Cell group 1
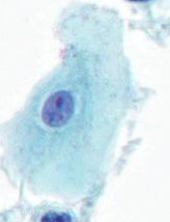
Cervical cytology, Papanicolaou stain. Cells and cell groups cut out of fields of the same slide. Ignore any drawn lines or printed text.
The finding here is intermediate squamous cell(s).
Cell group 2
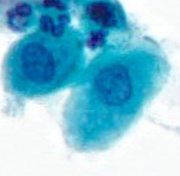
Seen here: squamous metaplasia (category: non-neoplastic finding).
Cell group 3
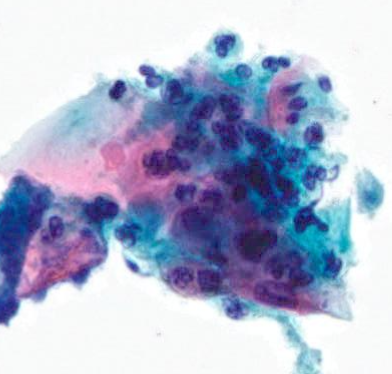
Read as polymorphonuclear neutrophil(s).
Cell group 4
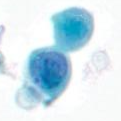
The finding here is squamous metaplasia.
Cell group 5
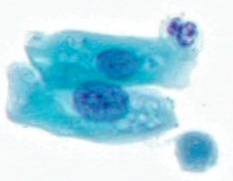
Read as squamous metaplasia.
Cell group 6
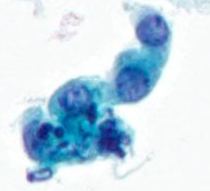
Squamous metaplasia.
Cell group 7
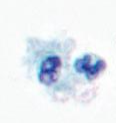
This shows polymorphonuclear neutrophil(s).
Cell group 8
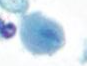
This shows Trichomonas vaginalis.